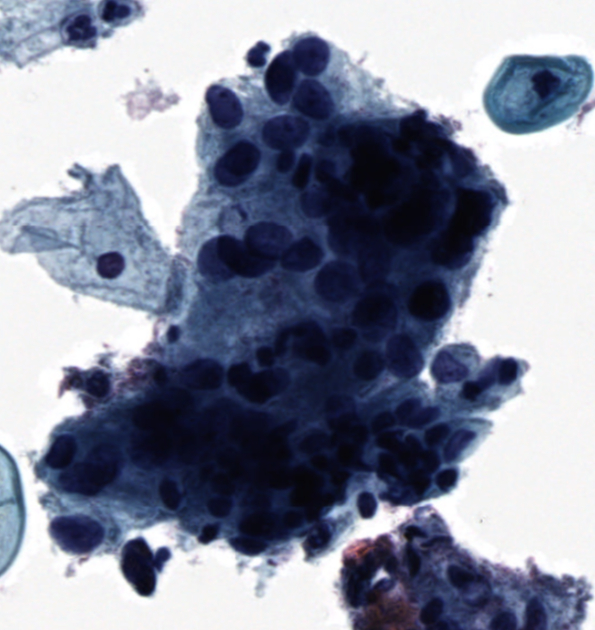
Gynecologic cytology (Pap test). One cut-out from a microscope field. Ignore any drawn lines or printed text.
This shows atypical endocervical cells, NOS.